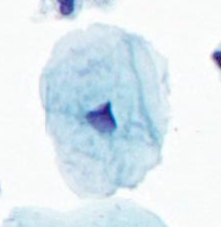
Papanicolaou-stained cervical cytology.
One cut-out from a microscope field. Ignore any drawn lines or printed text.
Seen here: intermediate squamous cell(s) (category: normal cellular component).